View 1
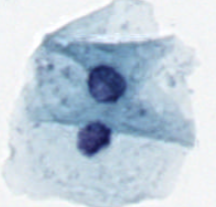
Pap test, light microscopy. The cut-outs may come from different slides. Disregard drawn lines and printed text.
{"finding": "intermediate squamous cell(s)", "category": "normal cellular component"}
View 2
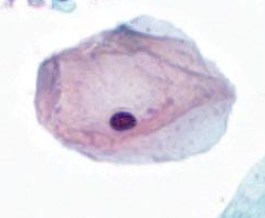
{"finding": "superficial squamous cell(s)", "category": "normal cellular component"}